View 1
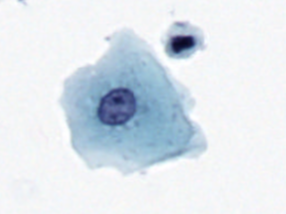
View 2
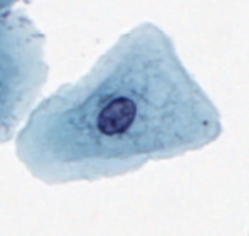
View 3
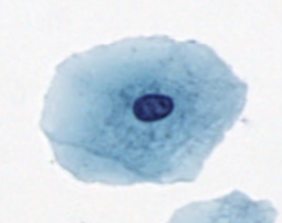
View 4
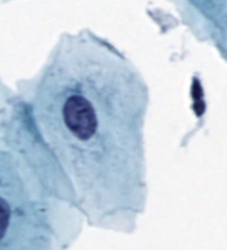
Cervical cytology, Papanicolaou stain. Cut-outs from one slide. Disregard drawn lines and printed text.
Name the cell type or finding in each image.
View 1: intermediate squamous cell(s)
View 2: intermediate squamous cell(s)
View 3: intermediate squamous cell(s)
View 4: intermediate squamous cell(s)